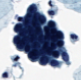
Cervical cytology, Papanicolaou stain.
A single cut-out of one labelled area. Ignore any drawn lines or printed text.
{"finding": "endocervical cell(s)", "category": "normal cellular component"}